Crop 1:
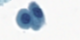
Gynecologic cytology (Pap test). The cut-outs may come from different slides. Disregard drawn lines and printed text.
Finding: parabasal cell(s)
Category: normal cellular component
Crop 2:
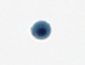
Finding: basal cell(s)
Category: normal cellular component